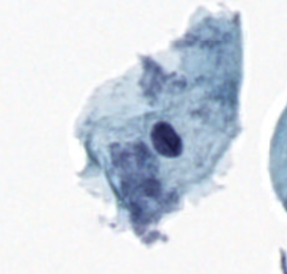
Cervical cytology, Papanicolaou stain.
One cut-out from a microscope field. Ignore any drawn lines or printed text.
Interpretation: superficial squamous cell(s).